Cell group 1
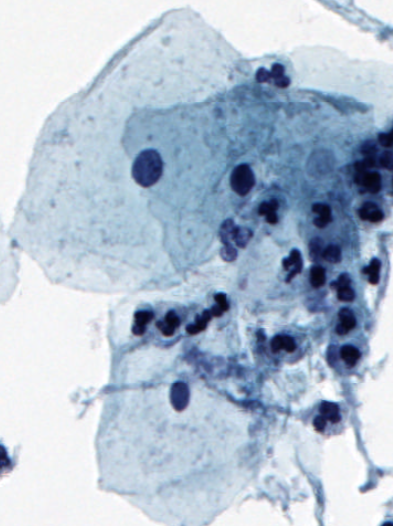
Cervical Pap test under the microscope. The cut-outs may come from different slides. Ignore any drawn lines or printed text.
Interpretation: intermediate squamous cell(s).
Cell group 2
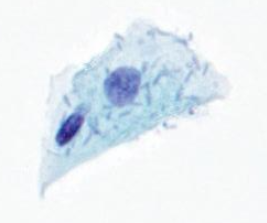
Intermediate squamous cell(s). Category: normal cellular component.
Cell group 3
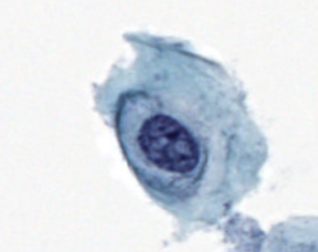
Interpretation: LSIL.
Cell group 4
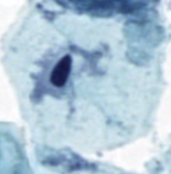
Superficial squamous cell(s).
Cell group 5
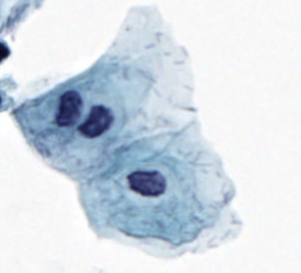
Intermediate squamous cell(s). Category: normal cellular component.